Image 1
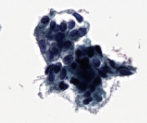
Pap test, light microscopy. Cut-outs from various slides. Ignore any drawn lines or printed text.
Finding: HSIL
Category: epithelial cell abnormality, squamous
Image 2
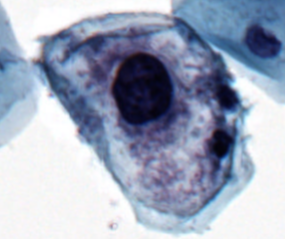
Finding: LSIL
Category: epithelial cell abnormality, squamous
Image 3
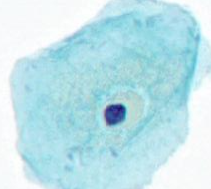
Finding: superficial squamous cell(s)
Category: normal cellular component
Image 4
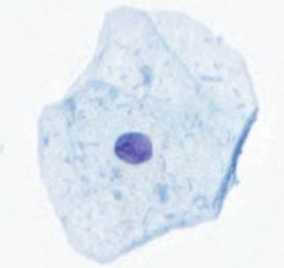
Finding: intermediate squamous cell(s)
Category: normal cellular component